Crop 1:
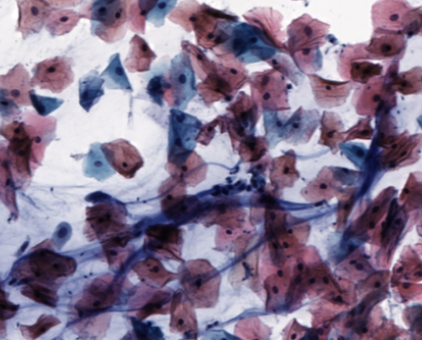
Pap test, light microscopy.
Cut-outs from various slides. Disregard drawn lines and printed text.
Finding: Candida spp.
Category: organism
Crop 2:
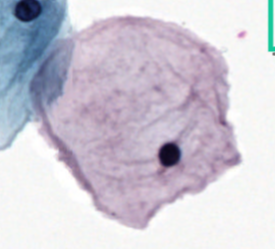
Finding: superficial squamous cell(s)
Category: normal cellular component
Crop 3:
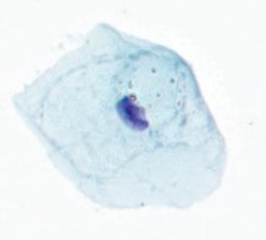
Finding: intermediate squamous cell(s)
Category: normal cellular component